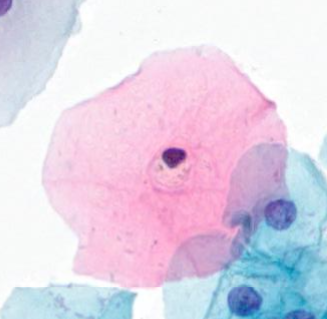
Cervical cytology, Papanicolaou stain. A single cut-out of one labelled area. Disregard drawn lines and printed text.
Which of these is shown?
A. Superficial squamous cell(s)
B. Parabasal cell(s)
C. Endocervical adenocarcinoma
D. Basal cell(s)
A. Superficial squamous cell(s)